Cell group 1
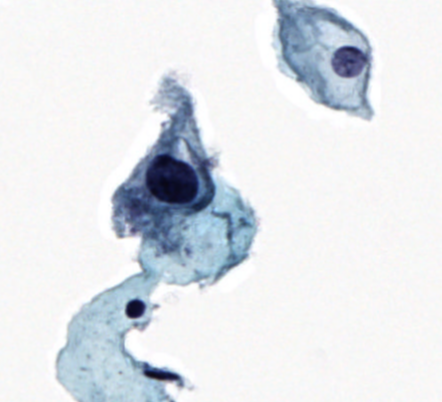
Pap test, light microscopy.
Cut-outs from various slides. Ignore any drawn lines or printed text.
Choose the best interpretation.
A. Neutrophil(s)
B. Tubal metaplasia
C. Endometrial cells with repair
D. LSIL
D. LSIL
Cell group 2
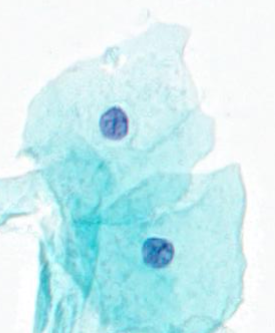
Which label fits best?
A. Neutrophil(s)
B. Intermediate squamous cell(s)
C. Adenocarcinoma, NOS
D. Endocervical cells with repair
B. Intermediate squamous cell(s)